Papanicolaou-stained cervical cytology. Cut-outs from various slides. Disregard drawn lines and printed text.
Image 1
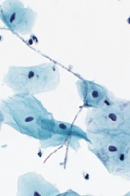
The finding here is fungal organisms morphologically consistent with Candida spp.
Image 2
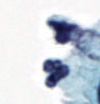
The finding here is polymorphonuclear neutrophil(s).
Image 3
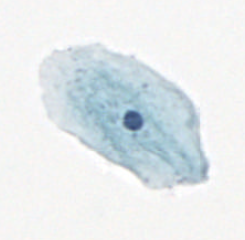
Read as superficial squamous cell(s).
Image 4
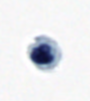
Read as polymorphonuclear neutrophil(s).
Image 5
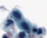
Seen here: squamous metaplasia (category: non-neoplastic finding).